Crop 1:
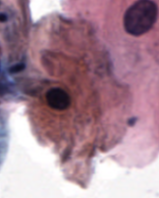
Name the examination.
Papanicolaou-stained cervical cytology.
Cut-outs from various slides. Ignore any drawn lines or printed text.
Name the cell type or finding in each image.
Interpretation: superficial squamous cell(s).
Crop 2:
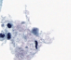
This shows Trichomonas vaginalis.
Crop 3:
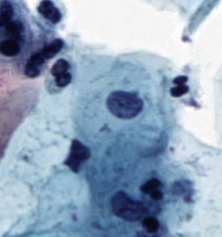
The finding here is intermediate squamous cell(s).
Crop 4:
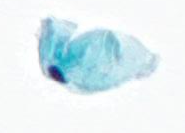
Superficial squamous cell(s). Category: normal cellular component.
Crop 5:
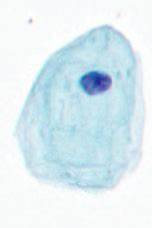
Intermediate squamous cell(s). Category: normal cellular component.